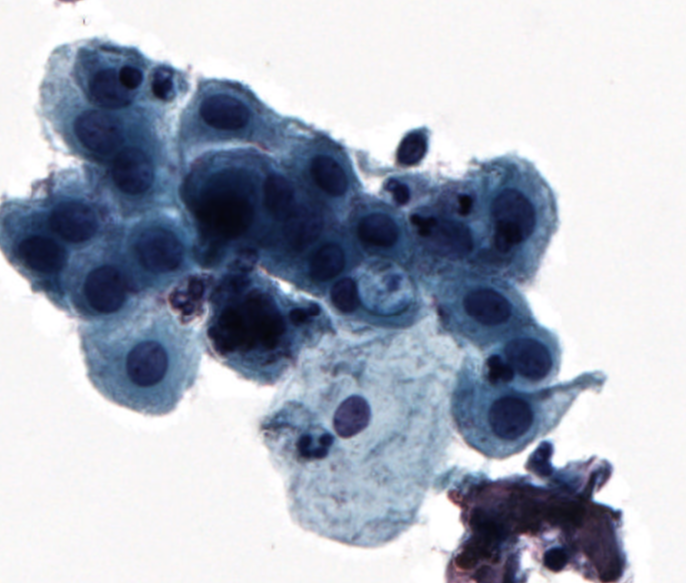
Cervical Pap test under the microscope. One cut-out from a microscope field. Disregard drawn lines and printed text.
Squamous metaplasia. Category: non-neoplastic finding.